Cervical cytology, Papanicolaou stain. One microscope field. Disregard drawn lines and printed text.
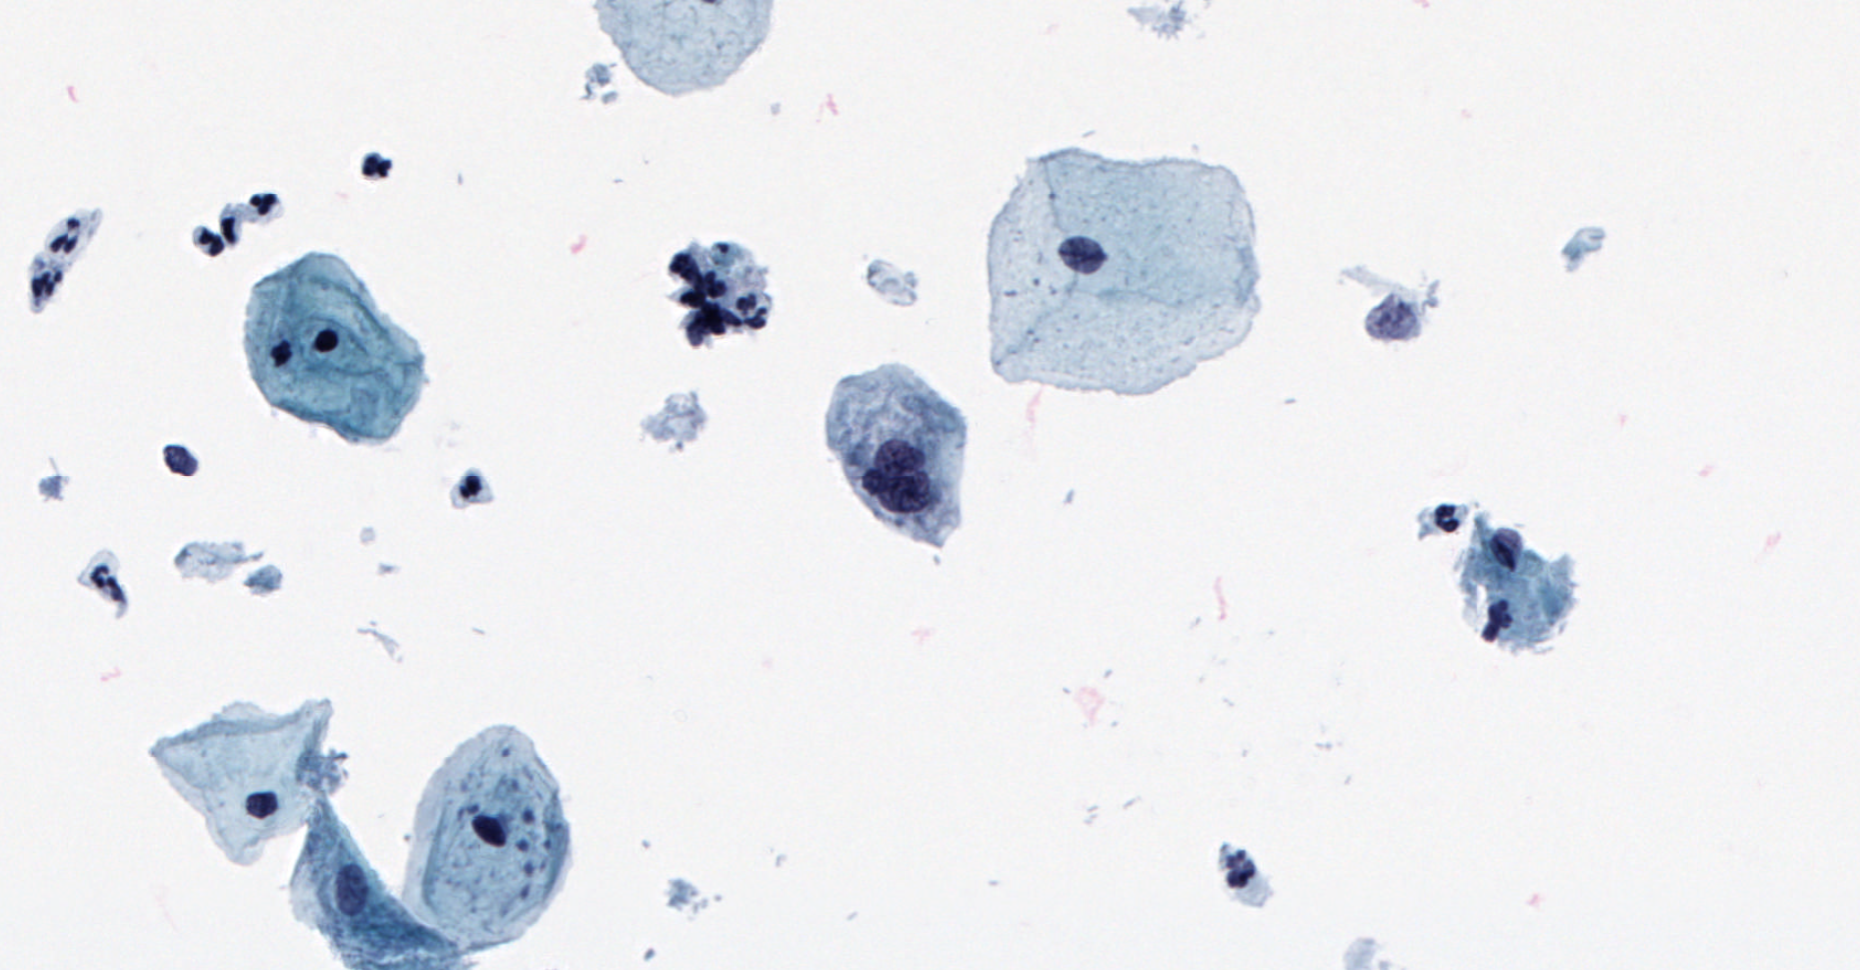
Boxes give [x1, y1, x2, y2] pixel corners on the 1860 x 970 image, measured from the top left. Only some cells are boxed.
1. Intermediate squamous cell(s): [22, 663, 367, 912]
2. Intermediate squamous cell(s): [159, 224, 524, 525]
3. Intermediate squamous cell(s): [367, 646, 658, 970]
4. Atypical squamous cells of undetermined significance (ASC-US): [736, 324, 1005, 633]
5. Intermediate squamous cell(s): [929, 86, 1320, 453]